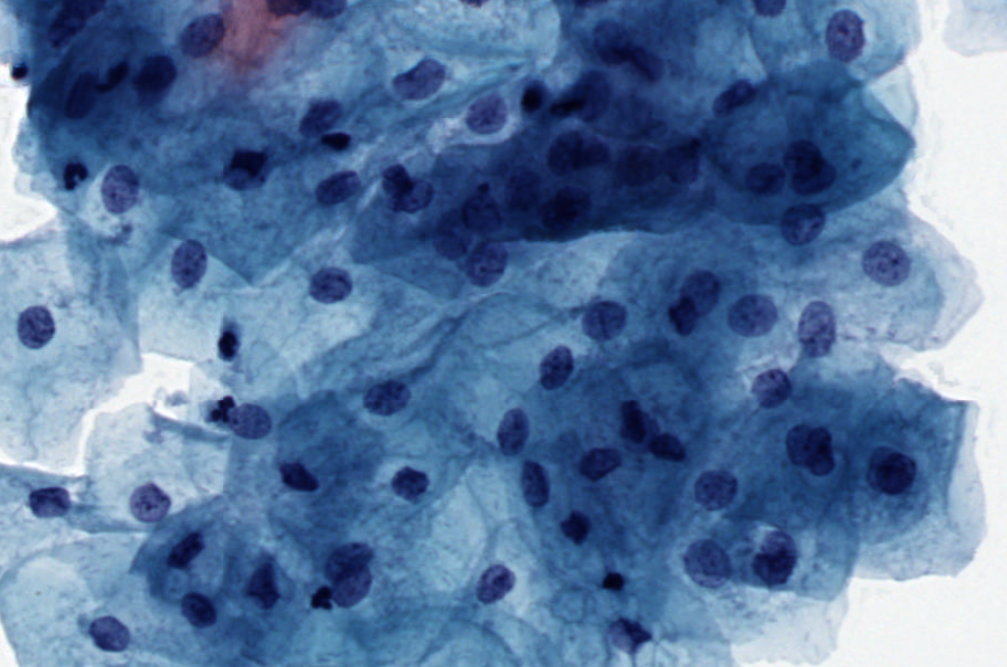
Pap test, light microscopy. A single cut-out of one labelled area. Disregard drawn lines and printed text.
Intermediate squamous cell(s). Category: normal cellular component.